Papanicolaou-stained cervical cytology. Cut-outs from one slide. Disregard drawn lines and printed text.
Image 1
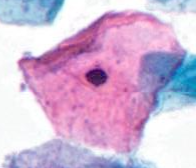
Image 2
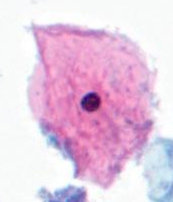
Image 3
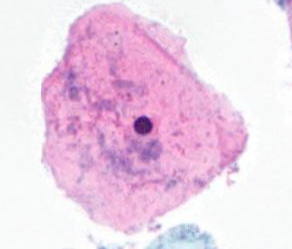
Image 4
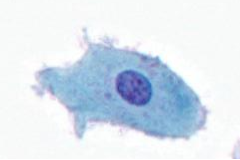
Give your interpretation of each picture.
Image 1: superficial squamous cell(s)
Image 2: superficial squamous cell(s)
Image 3: superficial squamous cell(s)
Image 4: squamous cell(s) with repair